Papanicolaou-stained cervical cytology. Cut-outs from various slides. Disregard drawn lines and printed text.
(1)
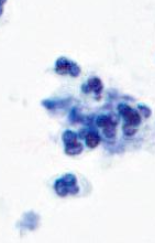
This shows polymorphonuclear neutrophil(s).
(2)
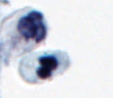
Interpretation: polymorphonuclear neutrophil(s).